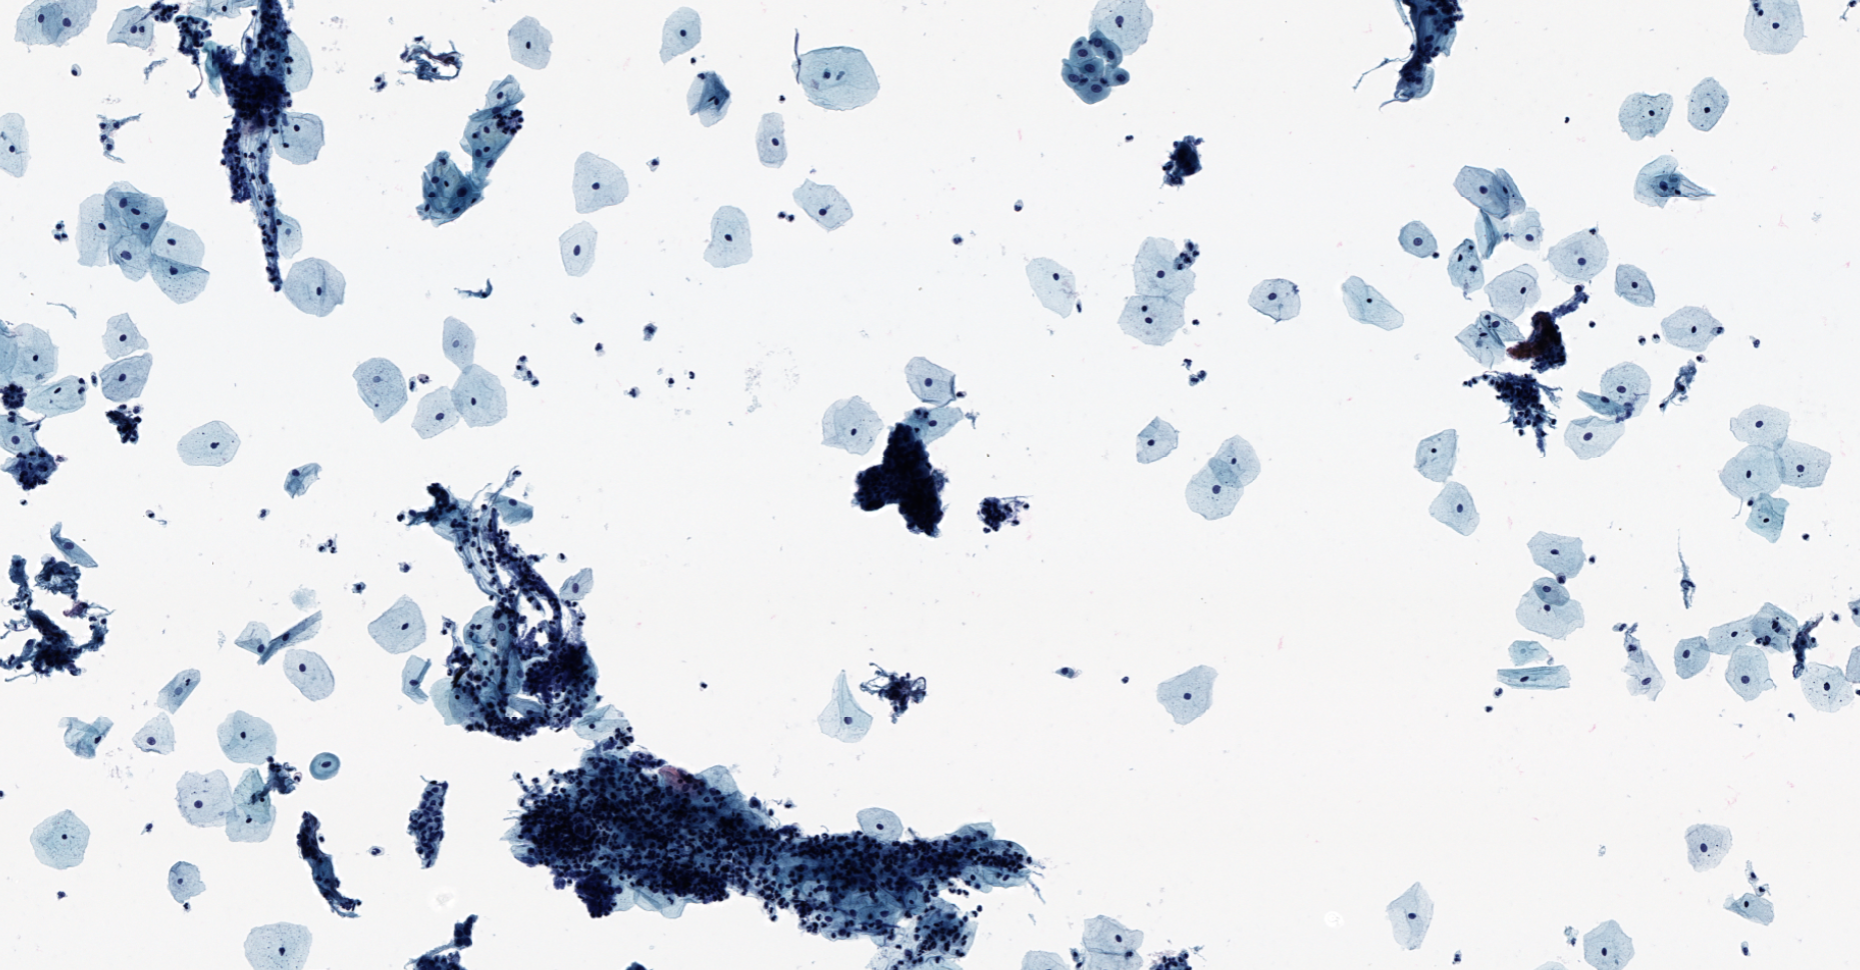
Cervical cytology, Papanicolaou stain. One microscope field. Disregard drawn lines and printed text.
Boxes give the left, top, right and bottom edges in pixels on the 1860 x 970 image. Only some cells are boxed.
- left=104, top=402, right=168, bottom=455: neutrophil(s)
- left=391, top=777, right=463, bottom=887: neutrophil(s)
- left=512, top=347, right=557, bottom=404: neutrophil(s)
- left=518, top=735, right=1066, bottom=958: neutrophil(s)
- left=569, top=303, right=732, bottom=404: neutrophil(s)
- left=935, top=181, right=1031, bottom=252: neutrophil(s)
- left=1033, top=650, right=1091, bottom=695: neutrophil(s)
- left=1038, top=27, right=1150, bottom=123: squamous metaplasia
- left=1183, top=355, right=1230, bottom=390: neutrophil(s)
- left=1494, top=303, right=1576, bottom=384: endometrial cells